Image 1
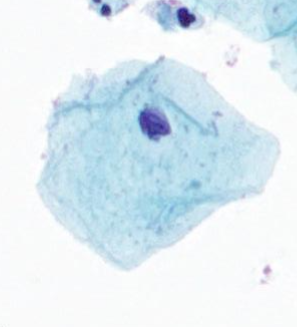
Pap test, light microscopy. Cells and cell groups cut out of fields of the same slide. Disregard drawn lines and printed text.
{"finding": "intermediate squamous cell(s)", "category": "normal cellular component"}
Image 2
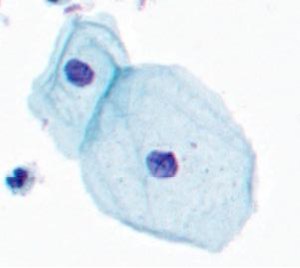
{"finding": "intermediate squamous cell(s)", "category": "normal cellular component"}
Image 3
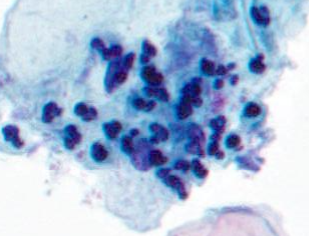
{"finding": "neutrophil(s)"}
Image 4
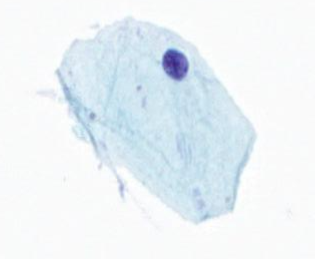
{"finding": "intermediate squamous cell(s)", "category": "normal cellular component"}
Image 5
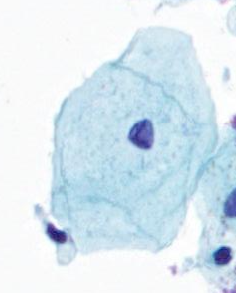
{"finding": "intermediate squamous cell(s)", "category": "normal cellular component"}
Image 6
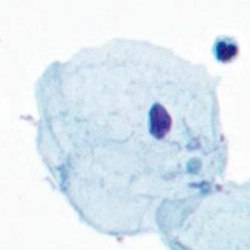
{"finding": "intermediate squamous cell(s)", "category": "normal cellular component"}
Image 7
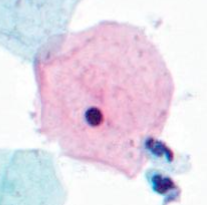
{"finding": "superficial squamous cell(s)", "category": "normal cellular component"}
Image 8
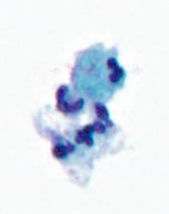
{"finding": "neutrophil(s)"}